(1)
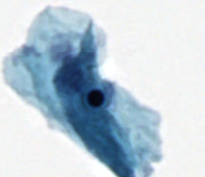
Cervical Pap test under the microscope.
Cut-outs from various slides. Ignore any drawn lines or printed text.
The finding here is superficial squamous cell(s).
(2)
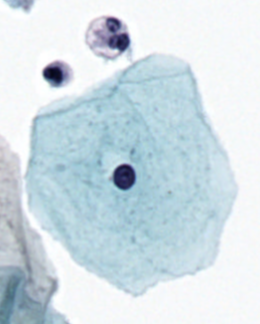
Superficial squamous cell(s).
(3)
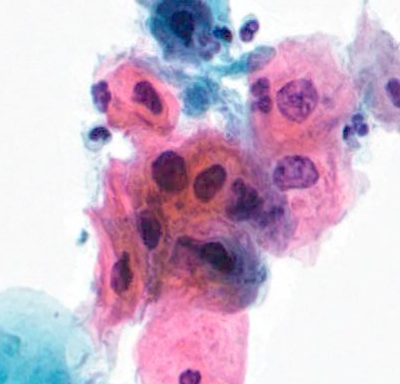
Low-grade squamous intraepithelial lesion (LSIL). Category: epithelial cell abnormality, squamous.
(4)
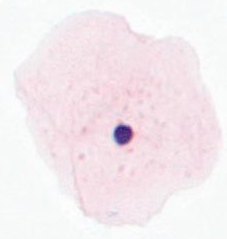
Read as superficial squamous cell(s).
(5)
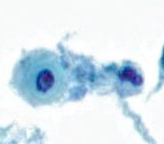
Parabasal cell(s).
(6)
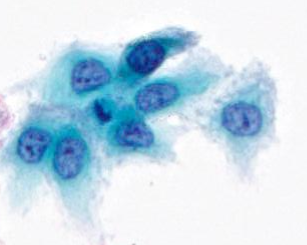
High-grade squamous intraepithelial lesion (HSIL). Category: epithelial cell abnormality, squamous.
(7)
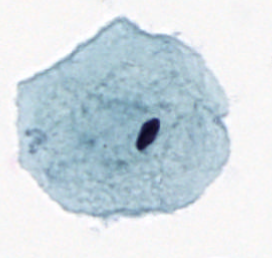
Intermediate squamous cell(s).
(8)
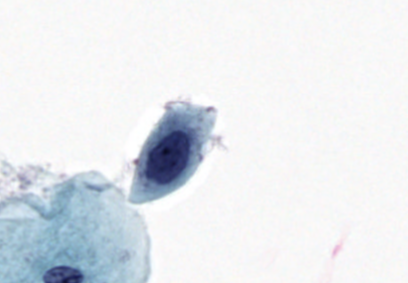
The finding here is high-grade squamous intraepithelial lesion (HSIL).